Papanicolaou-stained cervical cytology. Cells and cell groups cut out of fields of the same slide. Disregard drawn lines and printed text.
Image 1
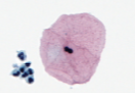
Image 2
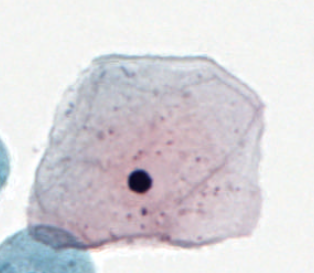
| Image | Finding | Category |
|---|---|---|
| 1 | superficial squamous cell(s) | normal cellular component |
| 2 | superficial squamous cell(s) | normal cellular component |